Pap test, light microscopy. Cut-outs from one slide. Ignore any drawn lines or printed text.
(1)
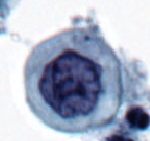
High-grade squamous intraepithelial lesion (HSIL).
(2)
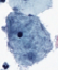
The finding here is Gardnerella vaginalis.
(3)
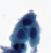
Parabasal cell(s). Category: normal cellular component.
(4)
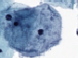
Gardnerella vaginalis.